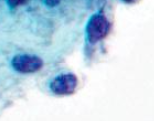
Pap test, light microscopy.
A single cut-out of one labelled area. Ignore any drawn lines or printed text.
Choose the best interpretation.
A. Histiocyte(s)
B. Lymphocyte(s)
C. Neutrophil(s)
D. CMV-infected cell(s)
A. Histiocyte(s)